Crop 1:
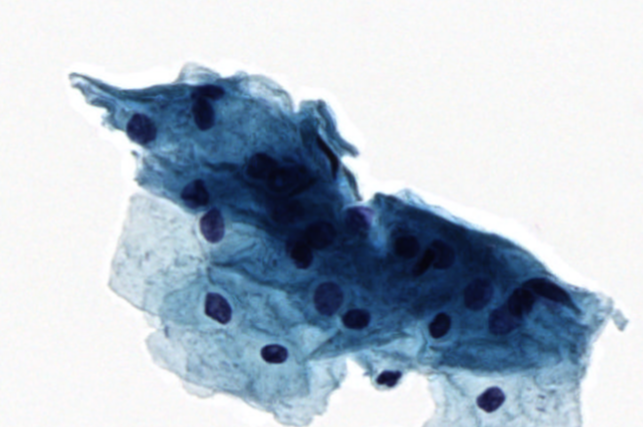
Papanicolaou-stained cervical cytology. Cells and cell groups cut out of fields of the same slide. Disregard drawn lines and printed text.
{"finding": "ASC-US", "category": "epithelial cell abnormality, squamous"}
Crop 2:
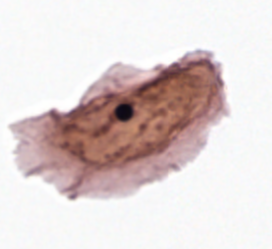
{"finding": "superficial squamous cell(s)", "category": "normal cellular component"}
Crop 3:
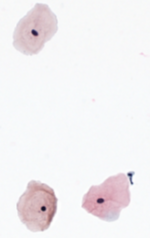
{"finding": "superficial squamous cell(s)", "category": "normal cellular component"}